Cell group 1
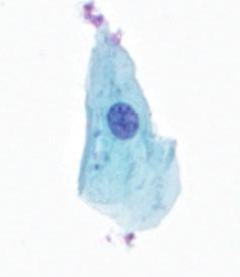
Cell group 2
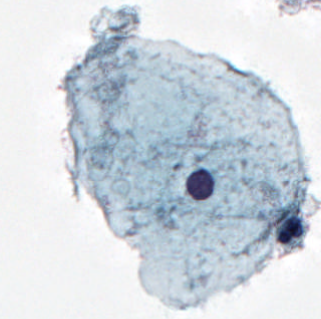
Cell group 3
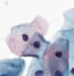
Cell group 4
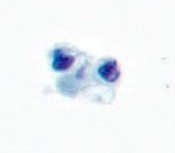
Cervical cytology, Papanicolaou stain.
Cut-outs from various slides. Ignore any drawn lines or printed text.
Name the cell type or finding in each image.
Cell group 1: intermediate squamous cell(s)
Cell group 2: superficial squamous cell(s)
Cell group 3: superficial squamous cell(s)
Cell group 4: polymorphonuclear neutrophil(s)